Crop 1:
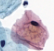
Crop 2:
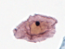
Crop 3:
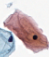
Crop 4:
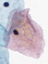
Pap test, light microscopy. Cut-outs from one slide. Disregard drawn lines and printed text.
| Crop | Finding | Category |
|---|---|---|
| 1 | superficial squamous cell(s) | normal cellular component |
| 2 | superficial squamous cell(s) | normal cellular component |
| 3 | superficial squamous cell(s) | normal cellular component |
| 4 | superficial squamous cell(s) | normal cellular component |